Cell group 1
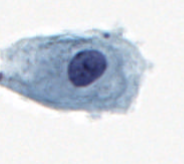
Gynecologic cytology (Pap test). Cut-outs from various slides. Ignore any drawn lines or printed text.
Finding: intermediate squamous cell(s)
Category: normal cellular component
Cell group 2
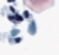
Finding: Trichomonas vaginalis
Category: organism
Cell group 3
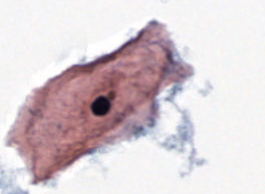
Finding: superficial squamous cell(s)
Category: normal cellular component
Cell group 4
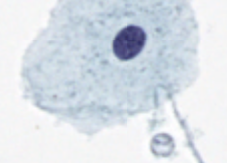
Finding: intermediate squamous cell(s)
Category: normal cellular component
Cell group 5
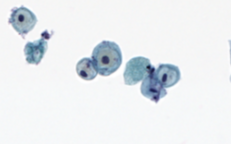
Finding: parabasal cell(s)
Category: normal cellular component